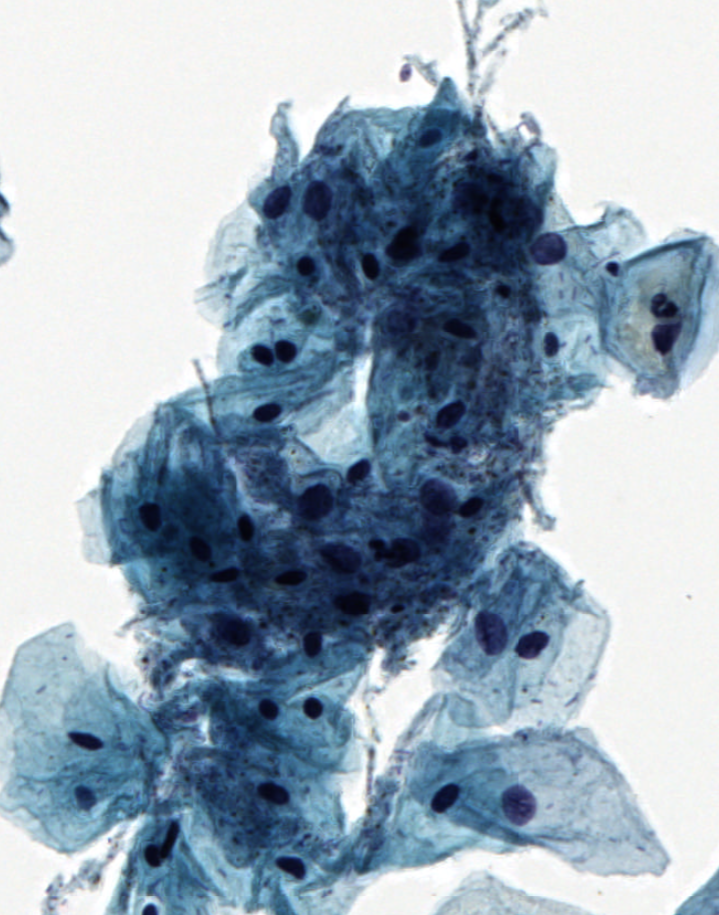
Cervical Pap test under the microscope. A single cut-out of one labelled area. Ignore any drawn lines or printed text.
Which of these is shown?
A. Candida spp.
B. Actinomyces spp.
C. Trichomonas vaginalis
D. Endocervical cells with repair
A. Candida spp.